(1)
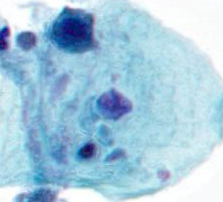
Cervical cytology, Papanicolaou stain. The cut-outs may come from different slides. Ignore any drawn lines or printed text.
Finding: intermediate squamous cell(s)
Category: normal cellular component
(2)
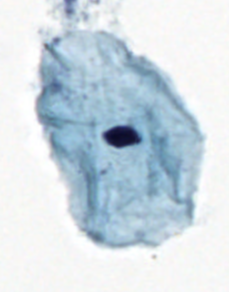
Finding: superficial squamous cell(s)
Category: normal cellular component